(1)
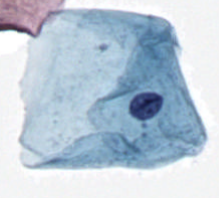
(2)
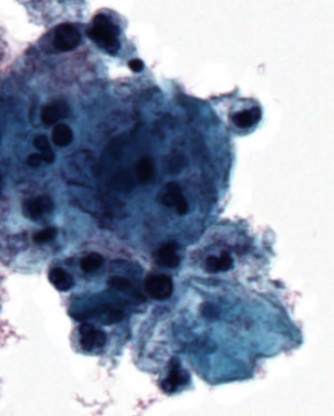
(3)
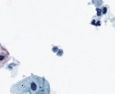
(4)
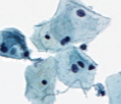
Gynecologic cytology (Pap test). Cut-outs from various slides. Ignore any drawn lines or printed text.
Image 1: intermediate squamous cell(s)
Image 2: intermediate squamous cell(s)
Image 3: Trichomonas vaginalis
Image 4: intermediate squamous cell(s)